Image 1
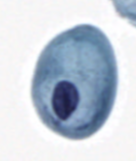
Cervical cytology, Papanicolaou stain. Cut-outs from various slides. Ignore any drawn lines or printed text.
Read as squamous metaplasia.
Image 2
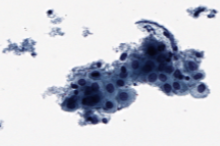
Parabasal cell(s). Category: normal cellular component.
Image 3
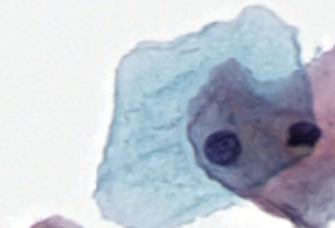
Read as ASC-US.
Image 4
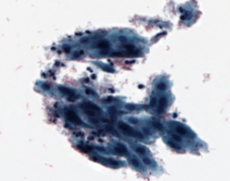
The finding here is parabasal cell(s).
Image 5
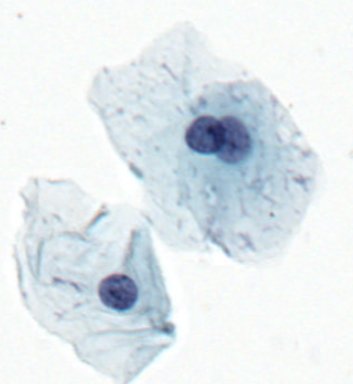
Read as intermediate squamous cell(s).
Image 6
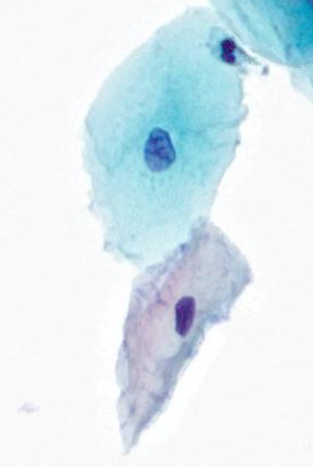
Intermediate squamous cell(s).
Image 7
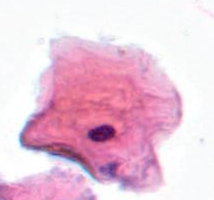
The finding here is superficial squamous cell(s).
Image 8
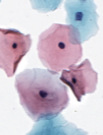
Interpretation: superficial squamous cell(s).